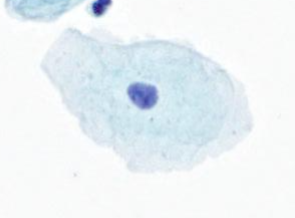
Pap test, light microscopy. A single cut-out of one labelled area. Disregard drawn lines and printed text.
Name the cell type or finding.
Seen here: intermediate squamous cell(s) (category: normal cellular component).